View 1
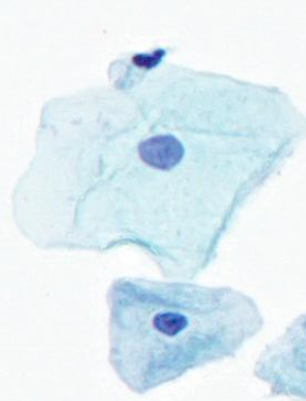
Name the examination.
Pap test, light microscopy.
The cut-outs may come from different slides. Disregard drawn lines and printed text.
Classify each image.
Interpretation: intermediate squamous cell(s).
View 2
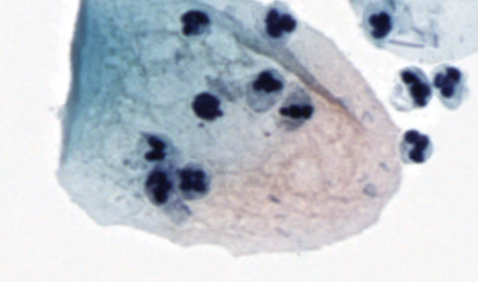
Read as superficial squamous cell(s).
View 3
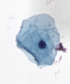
Read as intermediate squamous cell(s).
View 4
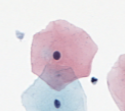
The finding here is superficial squamous cell(s).
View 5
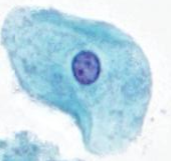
Intermediate squamous cell(s). Category: normal cellular component.
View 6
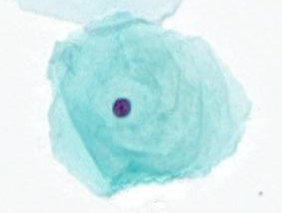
Seen here: superficial squamous cell(s) (category: normal cellular component).